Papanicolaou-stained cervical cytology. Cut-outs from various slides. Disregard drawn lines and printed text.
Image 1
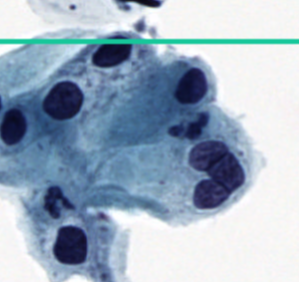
{"finding": "ASC-H", "category": "epithelial cell abnormality, squamous"}
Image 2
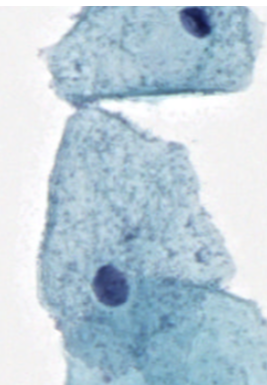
{"finding": "intermediate squamous cell(s)", "category": "normal cellular component"}
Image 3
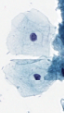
{"finding": "intermediate squamous cell(s)", "category": "normal cellular component"}
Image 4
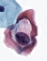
{"finding": "LSIL", "category": "epithelial cell abnormality, squamous"}
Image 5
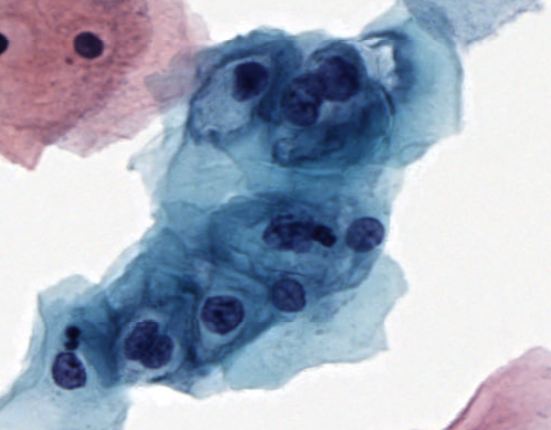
{"finding": "LSIL", "category": "epithelial cell abnormality, squamous"}
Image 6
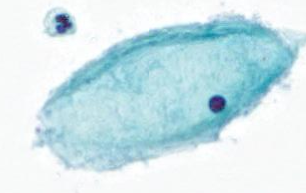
{"finding": "superficial squamous cell(s)", "category": "normal cellular component"}